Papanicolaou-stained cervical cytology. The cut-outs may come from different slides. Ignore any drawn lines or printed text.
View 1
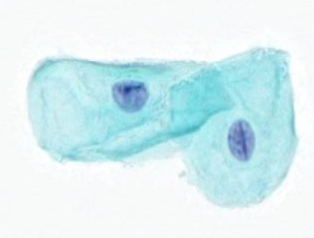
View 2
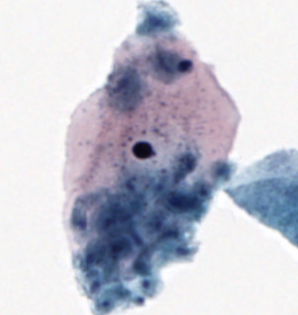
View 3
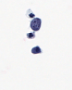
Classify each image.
View 1: intermediate squamous cell(s)
View 2: superficial squamous cell(s)
View 3: atypical squamous cells, cannot exclude HSIL (ASC-H)